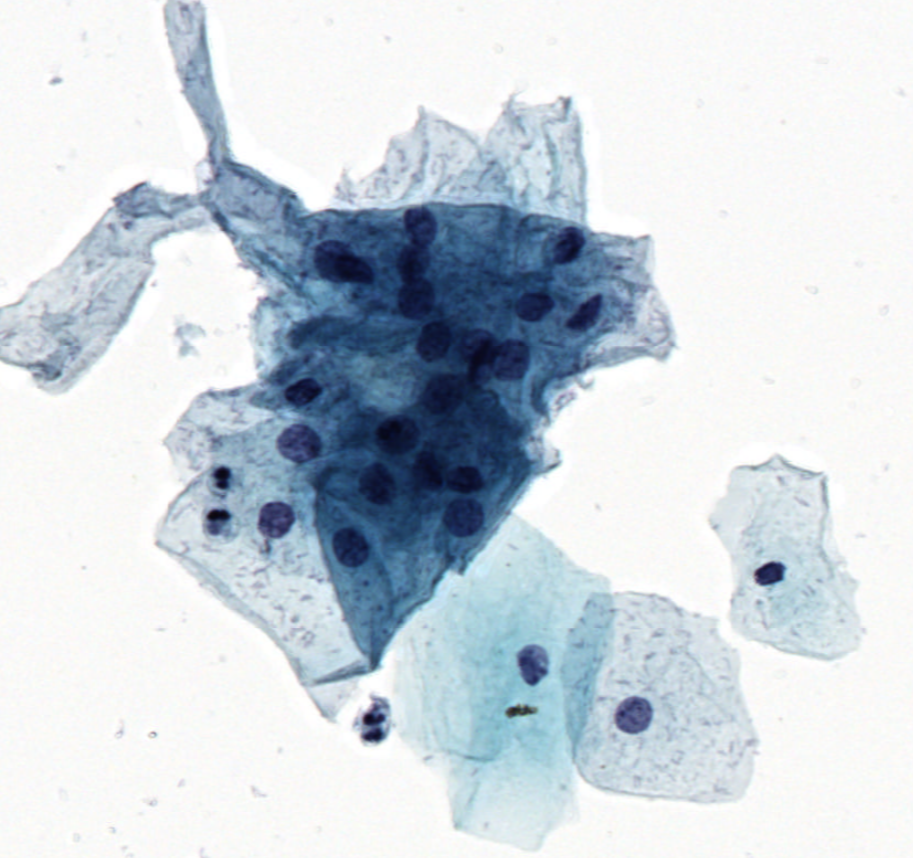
Gynecologic cytology (Pap test).
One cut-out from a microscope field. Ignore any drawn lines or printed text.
Intermediate squamous cell(s). Category: normal cellular component.